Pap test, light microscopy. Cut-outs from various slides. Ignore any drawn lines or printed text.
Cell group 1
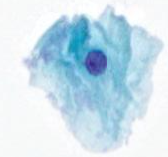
Finding: intermediate squamous cell(s)
Category: normal cellular component
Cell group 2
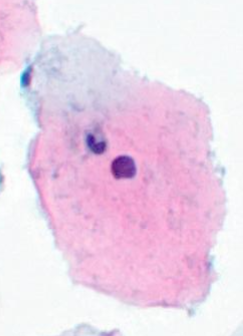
Finding: superficial squamous cell(s)
Category: normal cellular component